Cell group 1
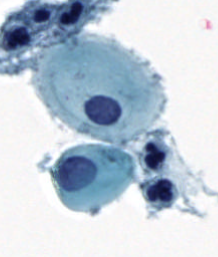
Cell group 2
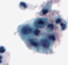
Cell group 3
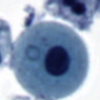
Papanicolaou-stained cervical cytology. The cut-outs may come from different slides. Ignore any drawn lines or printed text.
Cell group 1: parabasal cell(s)
Cell group 2: parabasal cell(s)
Cell group 3: parabasal cell(s)